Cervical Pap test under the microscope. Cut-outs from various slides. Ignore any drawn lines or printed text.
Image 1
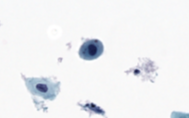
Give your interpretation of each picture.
Interpretation: atypical squamous cells of undetermined significance (ASC-US).
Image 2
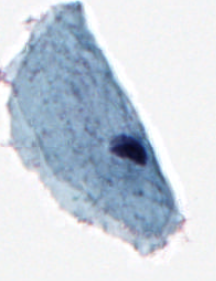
Read as intermediate squamous cell(s).
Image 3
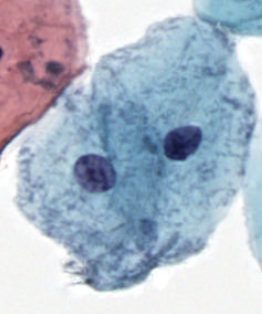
Seen here: intermediate squamous cell(s) (category: normal cellular component).
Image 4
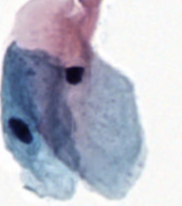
This shows intermediate squamous cell(s).
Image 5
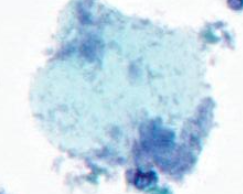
Interpretation: Gardnerella vaginalis (shift in flora suggestive of bacterial vaginosis).
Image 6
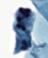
Gardnerella vaginalis (shift in flora suggestive of bacterial vaginosis).